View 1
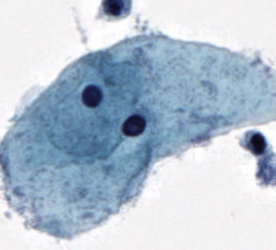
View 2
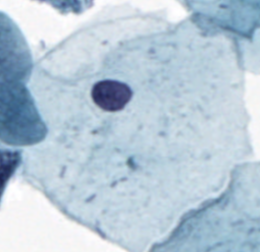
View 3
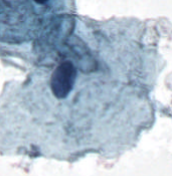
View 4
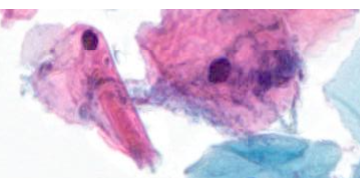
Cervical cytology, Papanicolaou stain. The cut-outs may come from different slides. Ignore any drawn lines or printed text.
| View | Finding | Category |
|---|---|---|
| 1 | superficial squamous cell(s) | normal cellular component |
| 2 | intermediate squamous cell(s) | normal cellular component |
| 3 | intermediate squamous cell(s) | normal cellular component |
| 4 | superficial squamous cell(s) | normal cellular component |